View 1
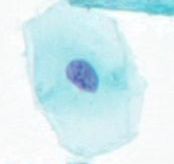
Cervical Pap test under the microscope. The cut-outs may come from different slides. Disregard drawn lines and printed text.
Read as intermediate squamous cell(s).
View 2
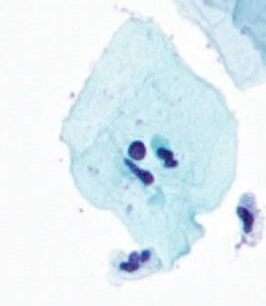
Superficial squamous cell(s).
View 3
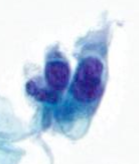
The finding here is endocervical cells with repair.